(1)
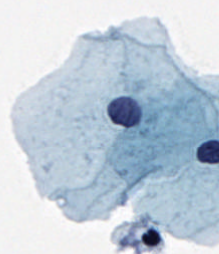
Gynecologic cytology (Pap test).
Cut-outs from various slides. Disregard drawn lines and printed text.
Interpretation: intermediate squamous cell(s).
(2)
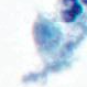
Trichomonas vaginalis. Category: organism.
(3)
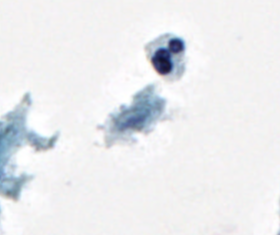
Read as Trichomonas vaginalis.
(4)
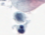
This shows Trichomonas vaginalis.